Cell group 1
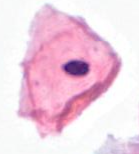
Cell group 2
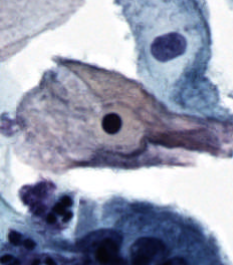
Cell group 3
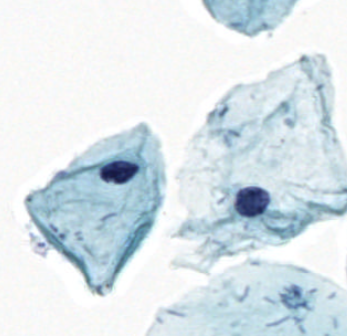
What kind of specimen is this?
Cervical cytology, Papanicolaou stain.
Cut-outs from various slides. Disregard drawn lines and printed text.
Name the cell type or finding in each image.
Cell group 1: superficial squamous cell(s)
Cell group 2: superficial squamous cell(s)
Cell group 3: intermediate squamous cell(s)